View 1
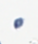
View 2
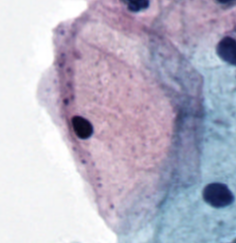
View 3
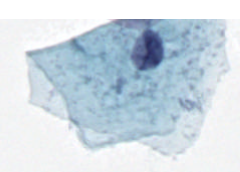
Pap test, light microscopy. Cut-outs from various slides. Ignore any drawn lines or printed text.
View 1: Trichomonas vaginalis
View 2: superficial squamous cell(s)
View 3: intermediate squamous cell(s)